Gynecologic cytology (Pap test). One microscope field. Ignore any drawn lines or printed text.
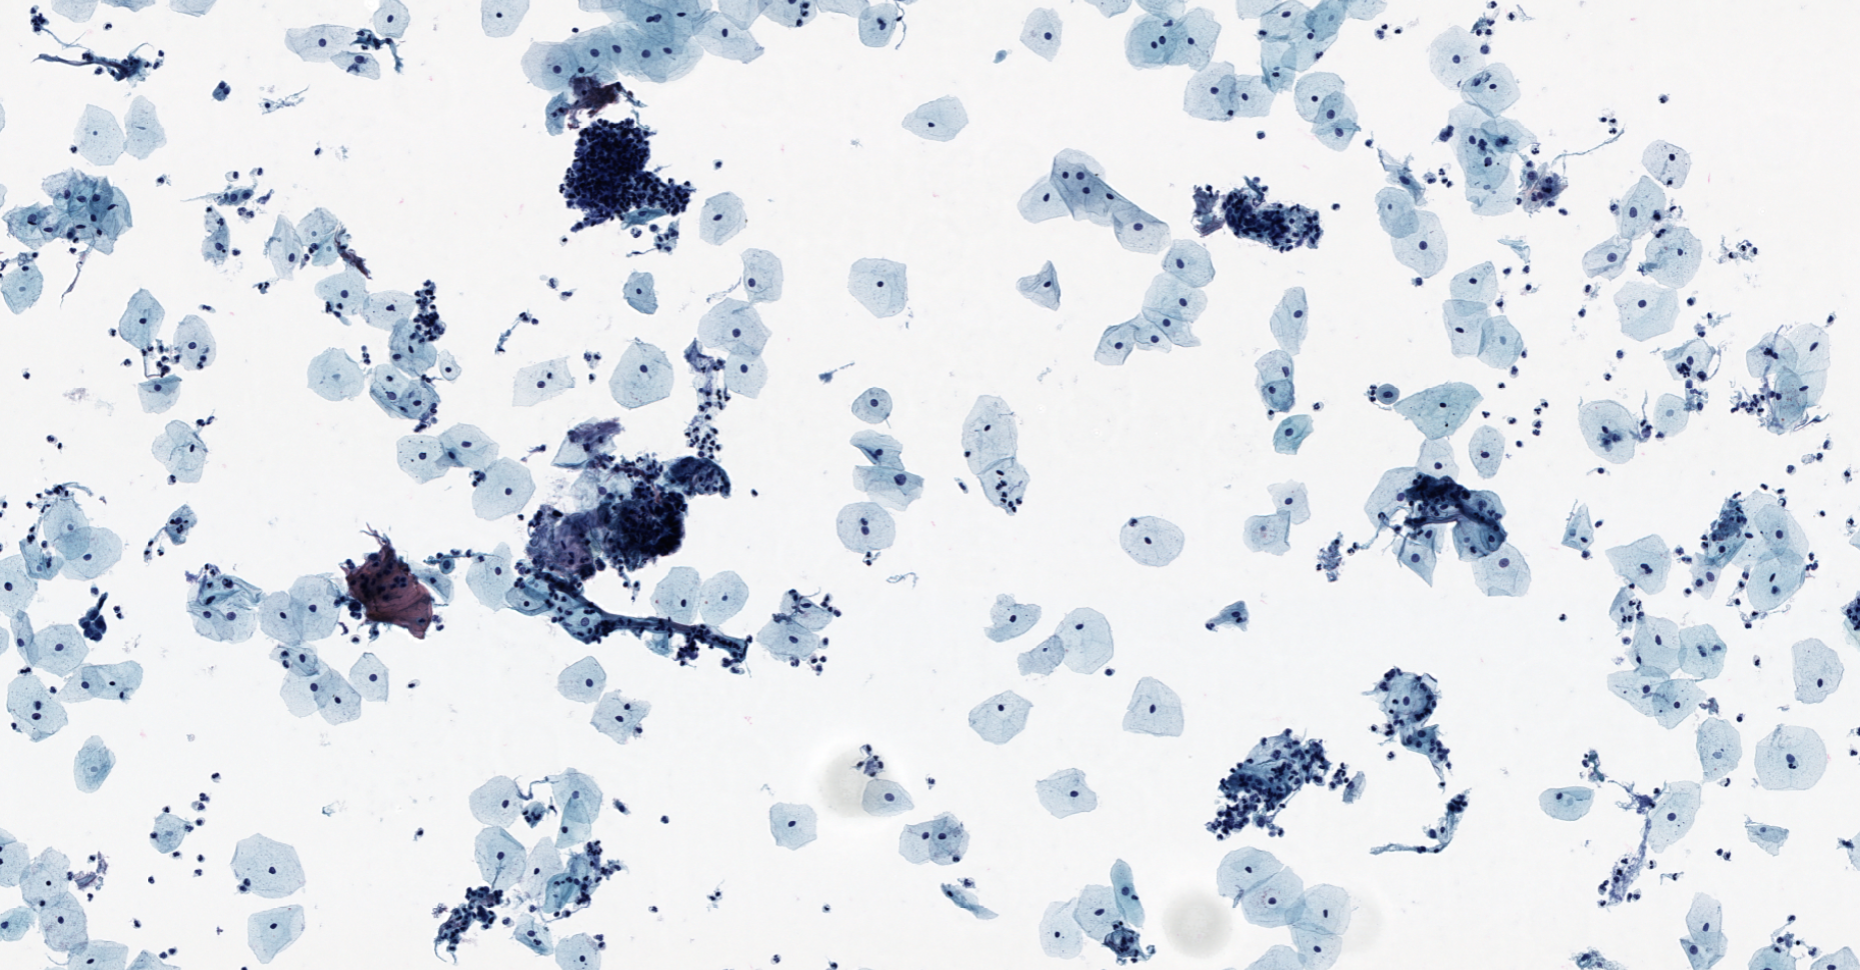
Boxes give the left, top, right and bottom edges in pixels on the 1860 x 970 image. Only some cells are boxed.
- left=31, top=415, right=84, bottom=459: polymorphonuclear neutrophil(s)
- left=181, top=759, right=253, bottom=835: polymorphonuclear neutrophil(s)
- left=407, top=275, right=469, bottom=353: polymorphonuclear neutrophil(s)
- left=550, top=109, right=701, bottom=239: polymorphonuclear neutrophil(s)
- left=1505, top=390, right=1557, bottom=450: polymorphonuclear neutrophil(s)
- left=1713, top=837, right=1746, bottom=874: polymorphonuclear neutrophil(s)
- left=1717, top=232, right=1767, bottom=278: polymorphonuclear neutrophil(s)